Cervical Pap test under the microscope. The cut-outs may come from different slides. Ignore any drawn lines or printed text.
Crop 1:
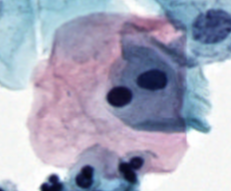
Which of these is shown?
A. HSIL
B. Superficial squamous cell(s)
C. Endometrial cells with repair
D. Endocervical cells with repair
B. Superficial squamous cell(s)
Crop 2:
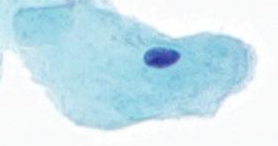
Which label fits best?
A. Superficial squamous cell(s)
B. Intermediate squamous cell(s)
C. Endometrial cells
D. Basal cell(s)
B. Intermediate squamous cell(s)